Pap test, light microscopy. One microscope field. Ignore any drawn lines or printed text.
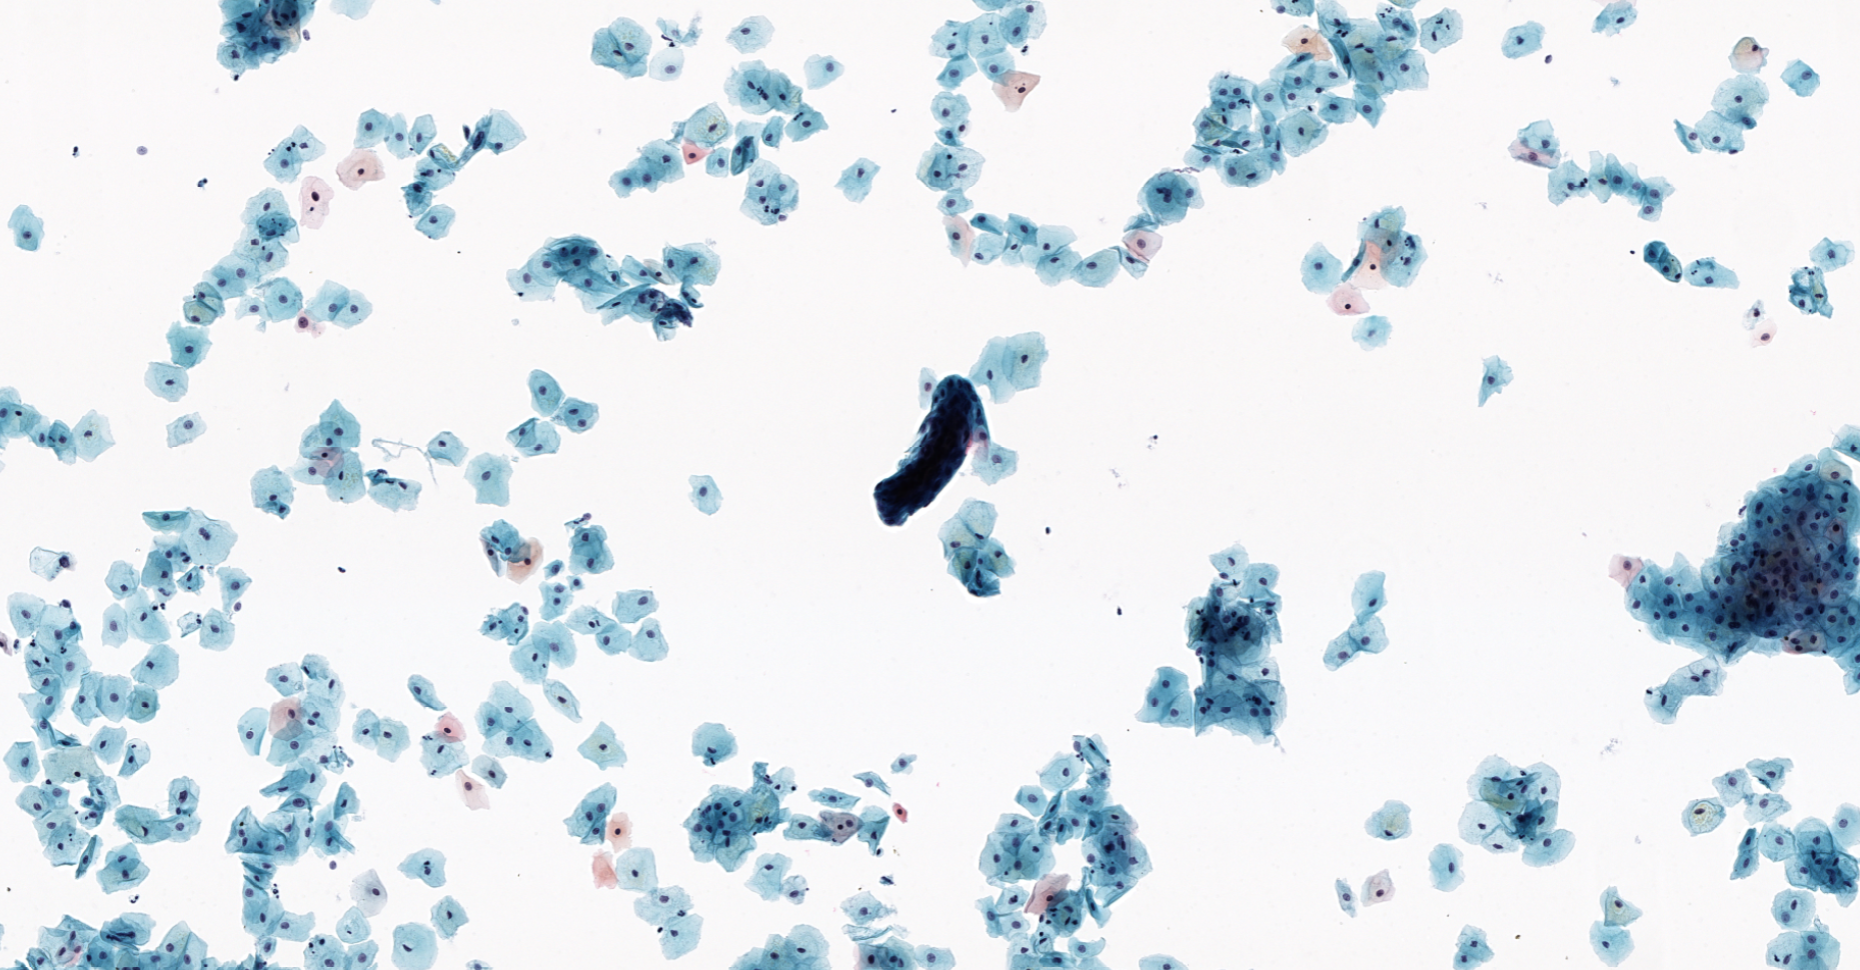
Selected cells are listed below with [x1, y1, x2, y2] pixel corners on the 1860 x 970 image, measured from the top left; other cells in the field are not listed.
ASC-H at [824, 337, 1001, 547]